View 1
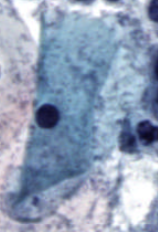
Cervical cytology, Papanicolaou stain.
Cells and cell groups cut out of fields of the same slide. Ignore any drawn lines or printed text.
Seen here: intermediate squamous cell(s) (category: normal cellular component).
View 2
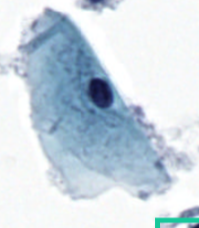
Intermediate squamous cell(s). Category: normal cellular component.
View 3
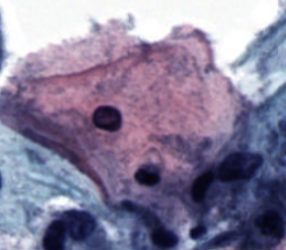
The finding here is Gardnerella vaginalis (shift in flora suggestive of bacterial vaginosis).
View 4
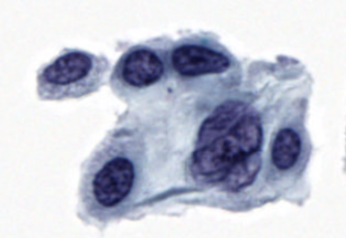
Read as HSIL.
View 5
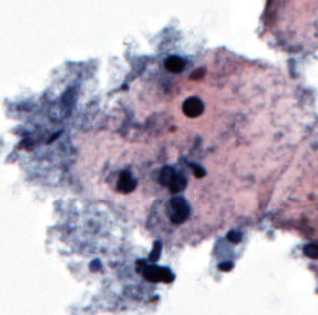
Interpretation: superficial squamous cell(s).
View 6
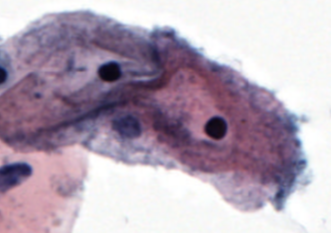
Read as superficial squamous cell(s).
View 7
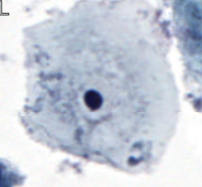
Interpretation: superficial squamous cell(s).
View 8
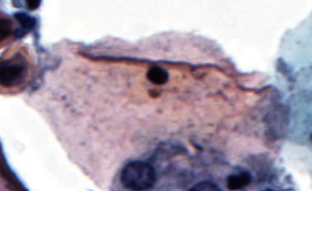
Superficial squamous cell(s).